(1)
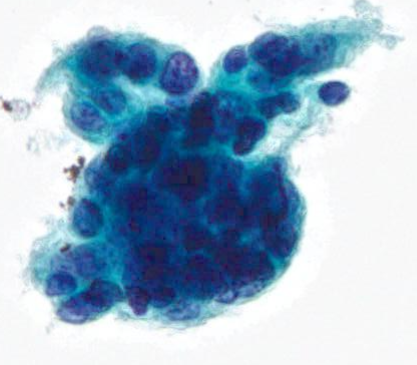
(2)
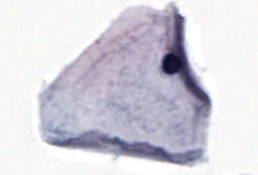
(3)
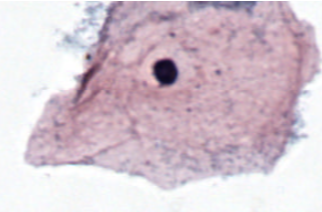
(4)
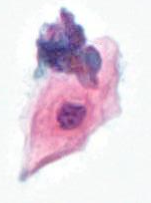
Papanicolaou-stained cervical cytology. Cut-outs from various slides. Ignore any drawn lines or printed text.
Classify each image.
Image 1: ASC-H
Image 2: superficial squamous cell(s)
Image 3: superficial squamous cell(s)
Image 4: keratotic change